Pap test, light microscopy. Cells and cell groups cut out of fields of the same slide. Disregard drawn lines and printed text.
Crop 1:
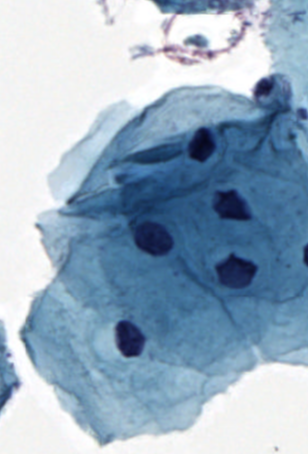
{"finding": "intermediate squamous cell(s)", "category": "normal cellular component"}
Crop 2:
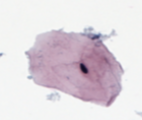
{"finding": "superficial squamous cell(s)", "category": "normal cellular component"}
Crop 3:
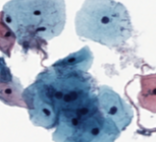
{"finding": "intermediate squamous cell(s)", "category": "normal cellular component"}
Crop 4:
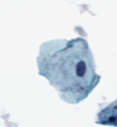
{"finding": "intermediate squamous cell(s)", "category": "normal cellular component"}
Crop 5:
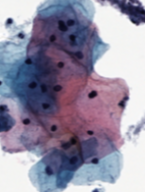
{"finding": "superficial squamous cell(s)", "category": "normal cellular component"}
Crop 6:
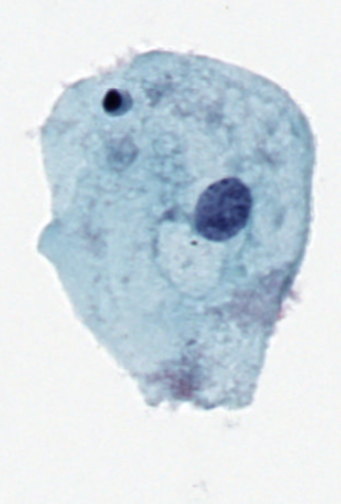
{"finding": "intermediate squamous cell(s)", "category": "normal cellular component"}